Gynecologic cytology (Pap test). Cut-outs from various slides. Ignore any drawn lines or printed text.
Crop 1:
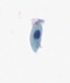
Finding: parabasal cell(s)
Category: normal cellular component
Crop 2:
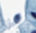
Finding: Trichomonas vaginalis
Category: organism
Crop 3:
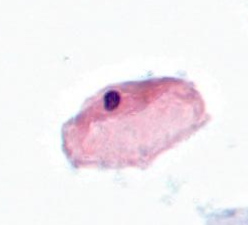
Finding: superficial squamous cell(s)
Category: normal cellular component
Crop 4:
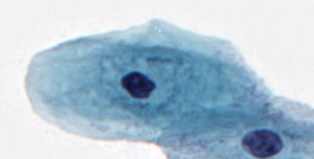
Finding: intermediate squamous cell(s)
Category: normal cellular component
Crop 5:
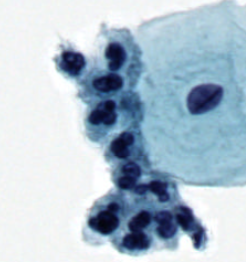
Finding: polymorphonuclear neutrophil(s)
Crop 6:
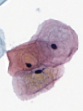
Finding: superficial squamous cell(s)
Category: normal cellular component